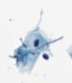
Papanicolaou-stained cervical cytology.
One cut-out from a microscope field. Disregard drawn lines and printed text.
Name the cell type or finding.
Seen here: Candida spp. (category: organism).